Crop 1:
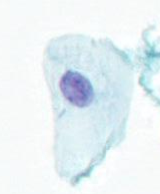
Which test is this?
Cervical cytology, Papanicolaou stain.
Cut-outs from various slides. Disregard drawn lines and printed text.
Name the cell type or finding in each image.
Intermediate squamous cell(s).
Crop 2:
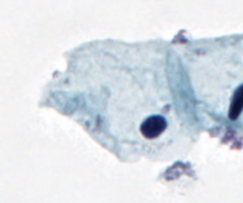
Read as intermediate squamous cell(s).
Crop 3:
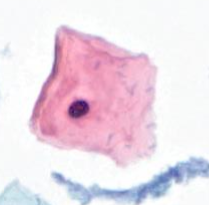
Read as superficial squamous cell(s).
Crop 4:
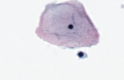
This shows superficial squamous cell(s).
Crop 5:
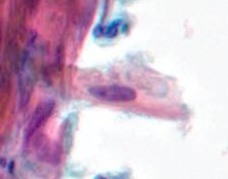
This shows ASC-US.
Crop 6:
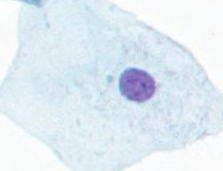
Intermediate squamous cell(s). Category: normal cellular component.
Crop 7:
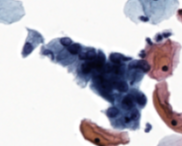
This shows endocervical glandular cell(s).
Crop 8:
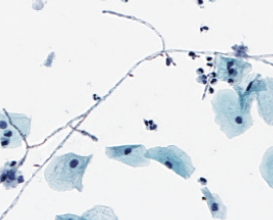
Fungal organisms morphologically consistent with Candida spp.